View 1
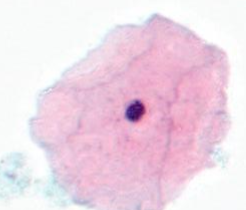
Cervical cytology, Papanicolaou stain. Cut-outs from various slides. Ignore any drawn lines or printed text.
Superficial squamous cell(s).
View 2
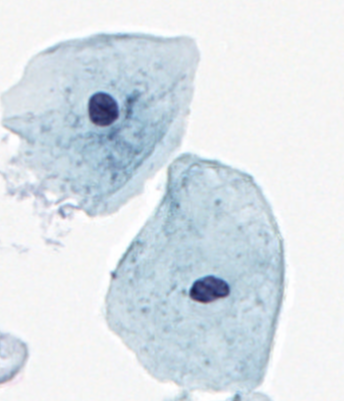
Read as intermediate squamous cell(s).
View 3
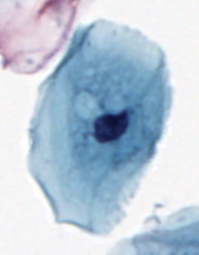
The finding here is intermediate squamous cell(s).
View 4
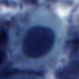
Read as parabasal cell(s).
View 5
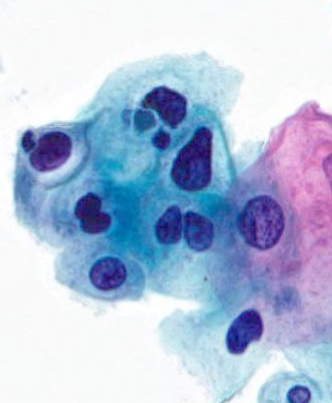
Read as LSIL.
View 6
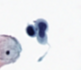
This shows ASC-H.
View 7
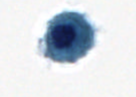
Interpretation: parabasal cell(s).
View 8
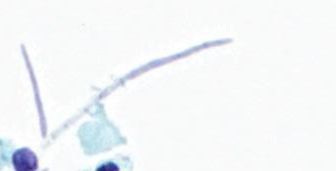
The finding here is fungal organisms morphologically consistent with Candida spp.